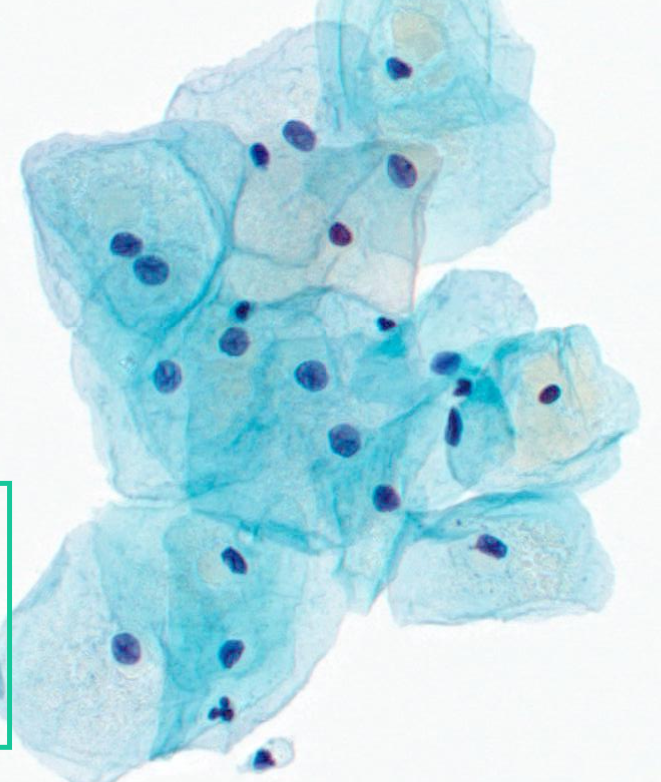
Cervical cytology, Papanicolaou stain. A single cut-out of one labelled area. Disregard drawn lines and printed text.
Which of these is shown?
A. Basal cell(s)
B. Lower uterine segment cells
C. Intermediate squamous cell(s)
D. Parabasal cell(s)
C. Intermediate squamous cell(s)